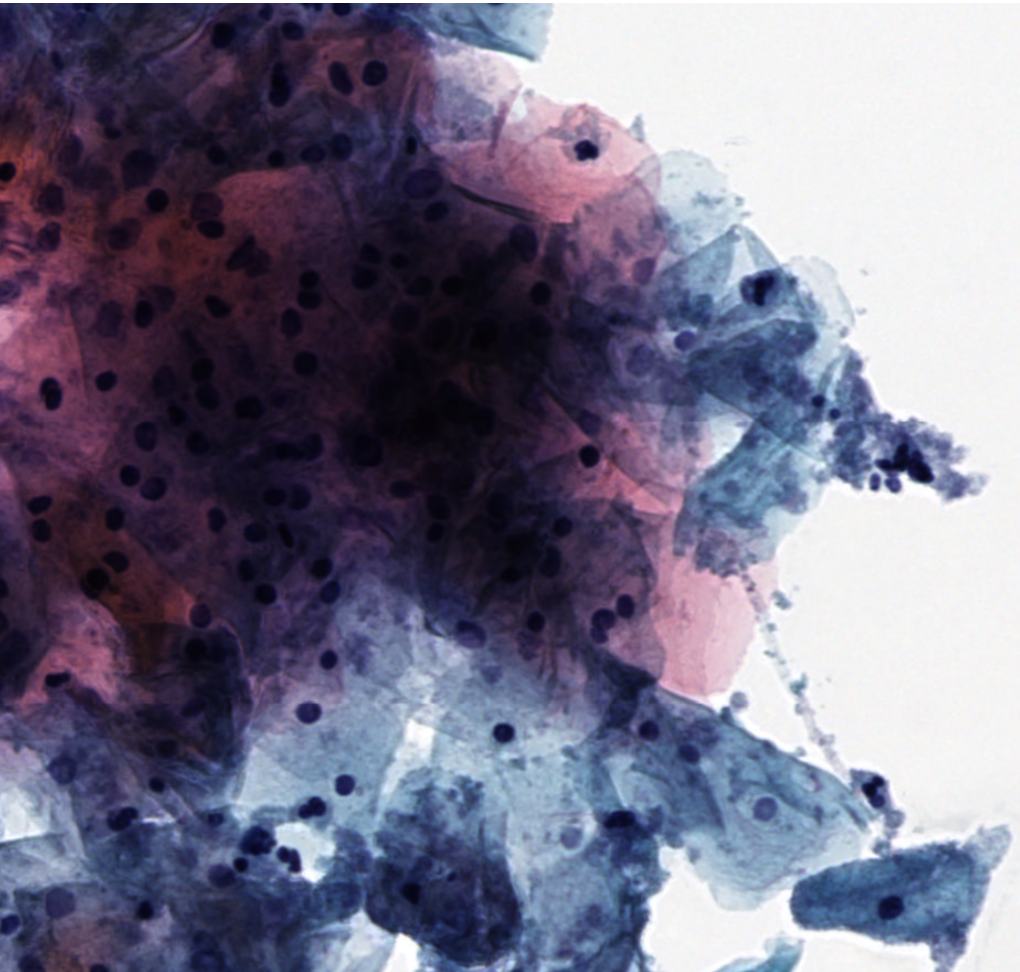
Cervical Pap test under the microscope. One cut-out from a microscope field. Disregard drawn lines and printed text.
This shows shift in flora suggestive of bacterial vaginosis.